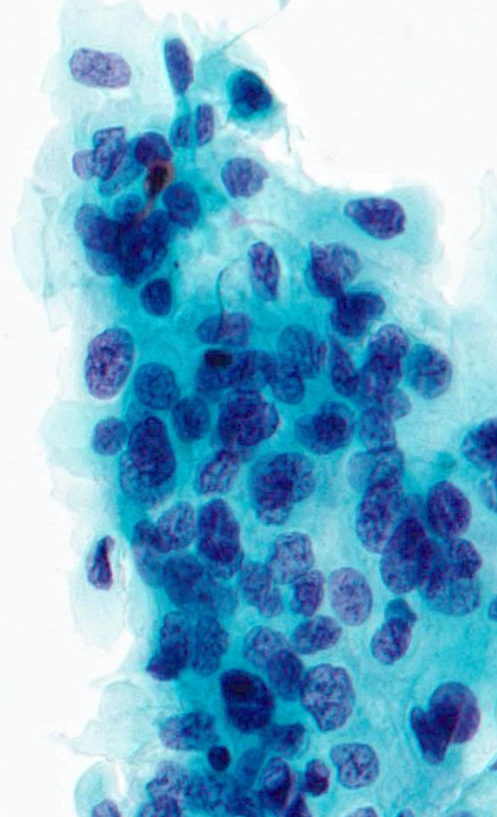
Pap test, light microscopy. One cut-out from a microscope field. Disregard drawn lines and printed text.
Interpretation: ASC-H.